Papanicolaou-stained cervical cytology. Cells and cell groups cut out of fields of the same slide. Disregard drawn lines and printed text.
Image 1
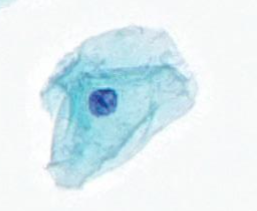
Finding: intermediate squamous cell(s)
Category: normal cellular component
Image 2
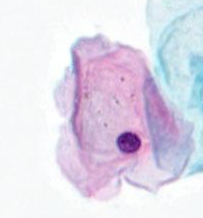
Finding: superficial squamous cell(s)
Category: normal cellular component
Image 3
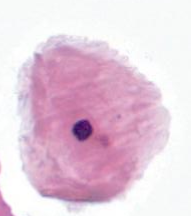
Finding: superficial squamous cell(s)
Category: normal cellular component
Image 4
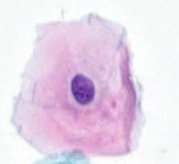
Finding: intermediate squamous cell(s)
Category: normal cellular component
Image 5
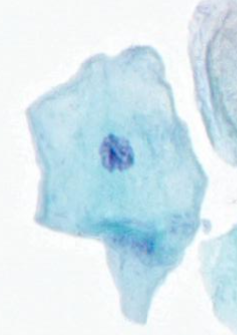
Finding: intermediate squamous cell(s)
Category: normal cellular component
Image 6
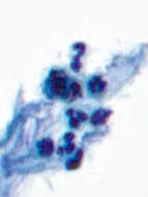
Finding: polymorphonuclear neutrophil(s)